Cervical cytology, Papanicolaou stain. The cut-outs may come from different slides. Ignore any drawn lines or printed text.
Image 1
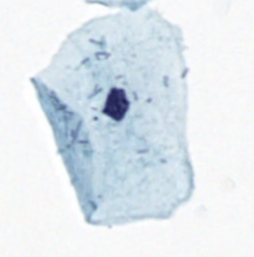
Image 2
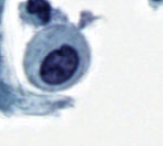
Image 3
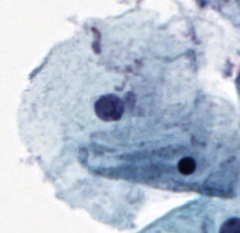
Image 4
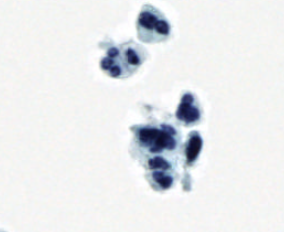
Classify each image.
Image 1: intermediate squamous cell(s)
Image 2: atypical squamous cells, cannot exclude HSIL (ASC-H)
Image 3: intermediate squamous cell(s)
Image 4: neutrophil(s)